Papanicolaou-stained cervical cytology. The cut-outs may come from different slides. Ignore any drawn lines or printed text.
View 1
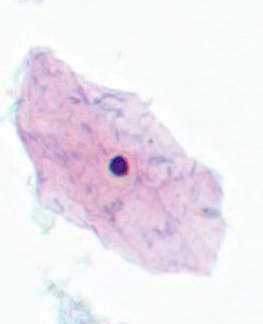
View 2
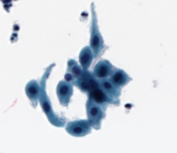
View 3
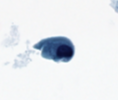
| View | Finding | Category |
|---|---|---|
| 1 | superficial squamous cell(s) | normal cellular component |
| 2 | squamous metaplasia | non-neoplastic finding |
| 3 | ASC-H | epithelial cell abnormality, squamous |